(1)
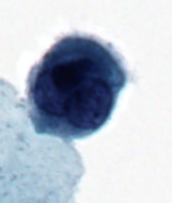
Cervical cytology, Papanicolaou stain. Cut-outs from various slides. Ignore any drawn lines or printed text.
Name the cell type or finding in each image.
Interpretation: atypical glandular cells, favor neoplastic.
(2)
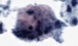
Gardnerella vaginalis.
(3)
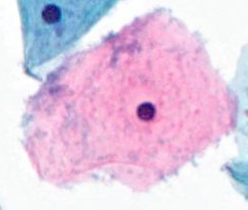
Gardnerella vaginalis. Category: organism.
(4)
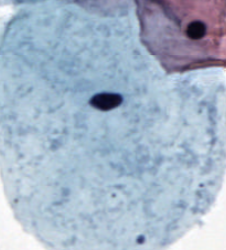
Superficial squamous cell(s).
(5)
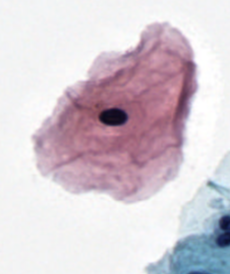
The finding here is superficial squamous cell(s).
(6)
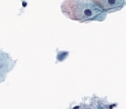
This shows Trichomonas vaginalis.